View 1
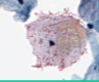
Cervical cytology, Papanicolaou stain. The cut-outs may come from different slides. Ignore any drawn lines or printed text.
Read as superficial squamous cell(s).
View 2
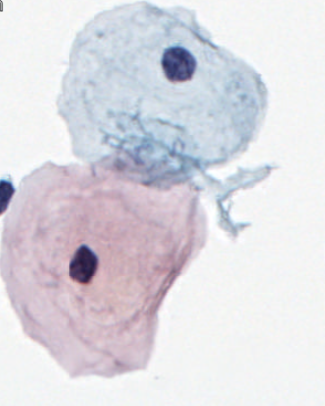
Interpretation: superficial squamous cell(s).
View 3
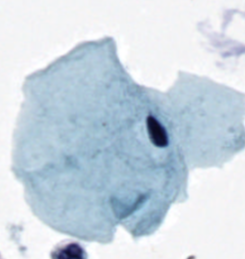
Read as superficial squamous cell(s).
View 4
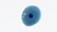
The finding here is parabasal cell(s).
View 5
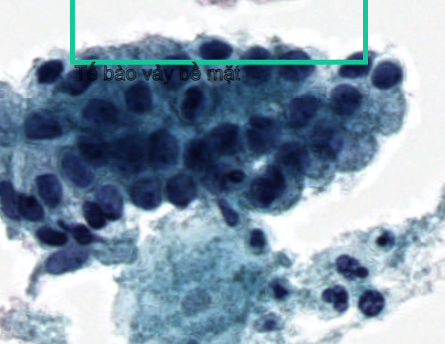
Endocervical cell(s).
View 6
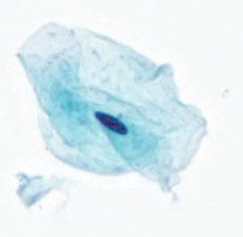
Interpretation: superficial squamous cell(s).